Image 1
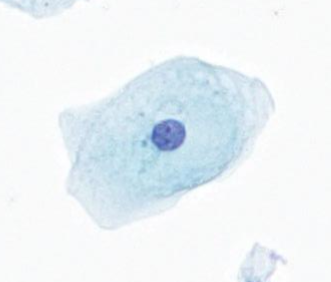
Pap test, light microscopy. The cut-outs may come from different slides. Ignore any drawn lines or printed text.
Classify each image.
Interpretation: intermediate squamous cell(s).
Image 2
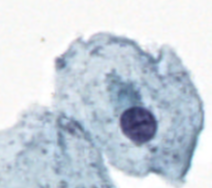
The finding here is intermediate squamous cell(s).
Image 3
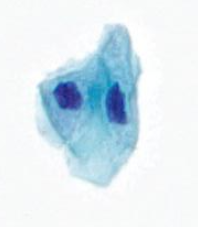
Read as superficial squamous cell(s).
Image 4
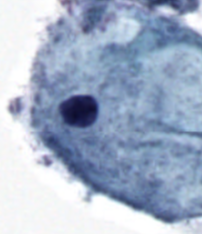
Superficial squamous cell(s).
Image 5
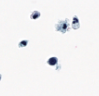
Polymorphonuclear neutrophil(s).